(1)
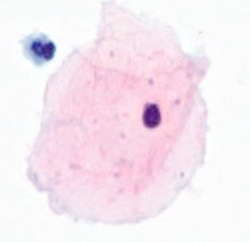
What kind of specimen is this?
Cervical cytology, Papanicolaou stain.
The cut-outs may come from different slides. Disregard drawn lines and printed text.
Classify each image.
The finding here is superficial squamous cell(s).
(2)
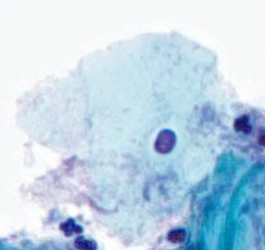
This shows intermediate squamous cell(s).
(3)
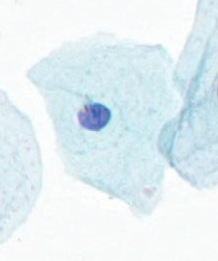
This shows intermediate squamous cell(s).
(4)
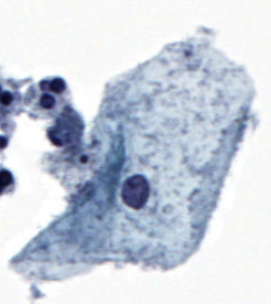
Intermediate squamous cell(s). Category: normal cellular component.
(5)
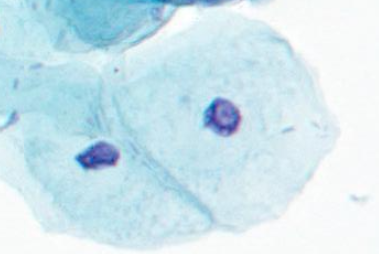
The finding here is superficial squamous cell(s).
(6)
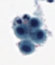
Parabasal cell(s). Category: normal cellular component.
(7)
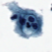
Interpretation: neutrophil(s).
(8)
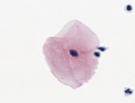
Superficial squamous cell(s).